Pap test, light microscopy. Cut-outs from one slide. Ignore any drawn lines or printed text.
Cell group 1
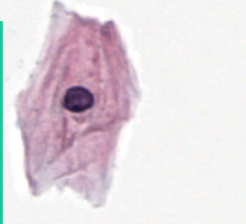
Intermediate squamous cell(s). Category: normal cellular component.
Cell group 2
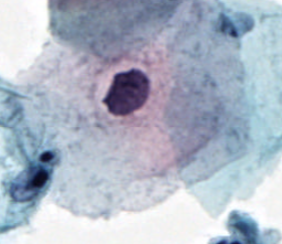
Seen here: squamous cell(s) with repair (category: non-neoplastic finding).
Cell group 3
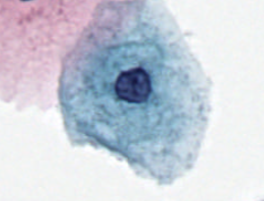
This shows intermediate squamous cell(s).